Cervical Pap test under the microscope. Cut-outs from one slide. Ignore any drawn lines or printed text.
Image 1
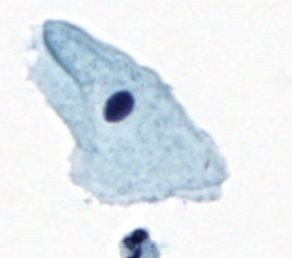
Finding: superficial squamous cell(s)
Category: normal cellular component
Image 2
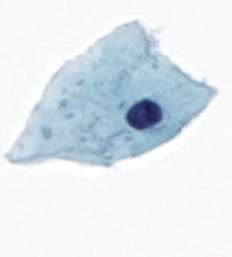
Finding: intermediate squamous cell(s)
Category: normal cellular component